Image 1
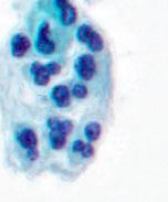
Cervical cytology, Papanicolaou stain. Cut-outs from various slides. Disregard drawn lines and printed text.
Interpretation: neutrophil(s).
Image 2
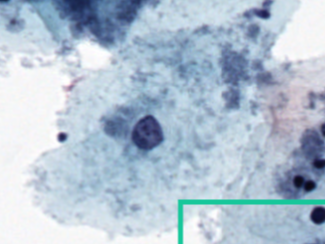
This shows intermediate squamous cell(s).